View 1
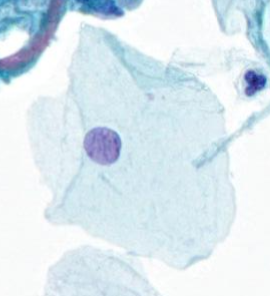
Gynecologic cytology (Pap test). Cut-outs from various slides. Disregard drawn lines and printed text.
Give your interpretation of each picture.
Seen here: intermediate squamous cell(s) (category: normal cellular component).
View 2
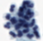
Interpretation: polymorphonuclear neutrophil(s).
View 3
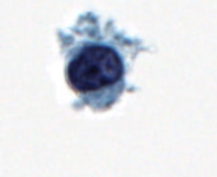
The finding here is HSIL.
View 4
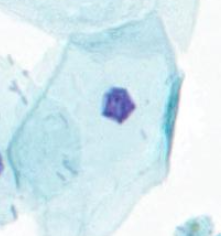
This shows superficial squamous cell(s).
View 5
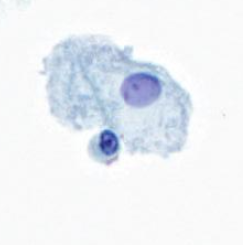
Seen here: atypical squamous cells of undetermined significance (ASC-US) (category: epithelial cell abnormality, squamous).